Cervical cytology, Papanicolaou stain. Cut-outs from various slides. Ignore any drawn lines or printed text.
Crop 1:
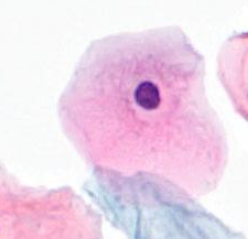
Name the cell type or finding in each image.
This shows superficial squamous cell(s).
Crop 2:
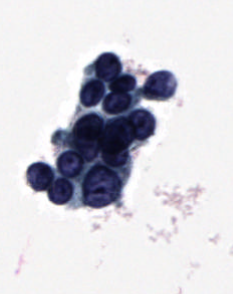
Atypical glandular cells, NOS. Category: epithelial cell abnormality, glandular.
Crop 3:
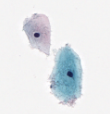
The finding here is superficial squamous cell(s).
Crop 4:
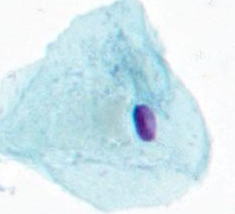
The finding here is superficial squamous cell(s).